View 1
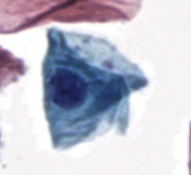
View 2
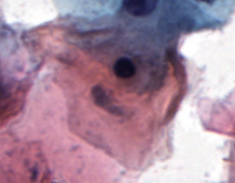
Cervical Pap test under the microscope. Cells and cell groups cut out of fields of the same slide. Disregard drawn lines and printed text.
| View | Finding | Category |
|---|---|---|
| 1 | squamous metaplasia | non-neoplastic finding |
| 2 | superficial squamous cell(s) | normal cellular component |